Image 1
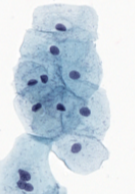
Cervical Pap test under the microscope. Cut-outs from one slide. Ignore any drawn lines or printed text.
The finding here is intermediate squamous cell(s).
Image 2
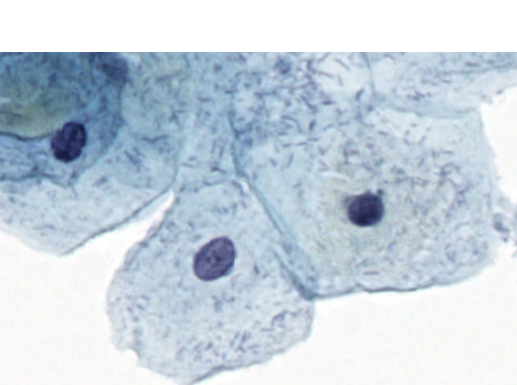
The finding here is intermediate squamous cell(s).
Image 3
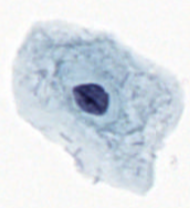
This shows intermediate squamous cell(s).
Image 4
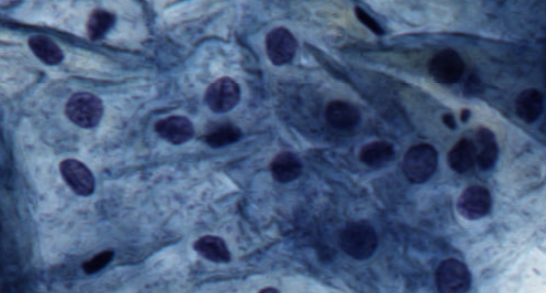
The finding here is squamous cell(s) with repair.